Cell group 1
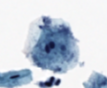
Gynecologic cytology (Pap test).
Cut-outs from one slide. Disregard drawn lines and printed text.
Finding: Gardnerella vaginalis
Category: organism
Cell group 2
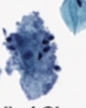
Finding: Gardnerella vaginalis
Category: organism
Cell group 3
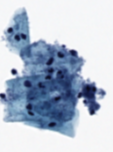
Finding: Gardnerella vaginalis
Category: organism
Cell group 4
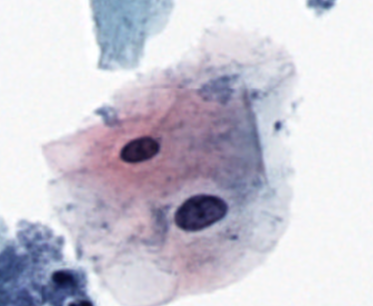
Finding: superficial squamous cell(s)
Category: normal cellular component
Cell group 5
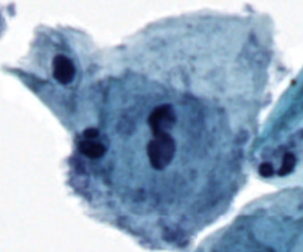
Finding: intermediate squamous cell(s)
Category: normal cellular component
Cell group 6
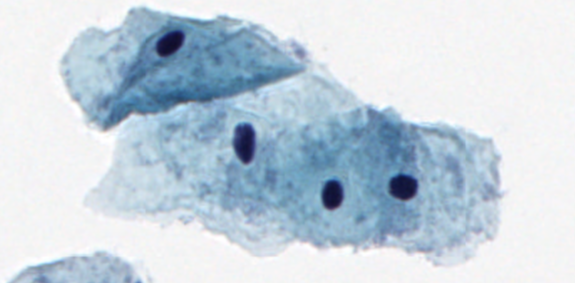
Finding: superficial squamous cell(s)
Category: normal cellular component